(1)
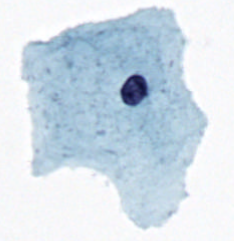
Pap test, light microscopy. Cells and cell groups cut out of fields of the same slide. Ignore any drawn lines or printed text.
This shows intermediate squamous cell(s).
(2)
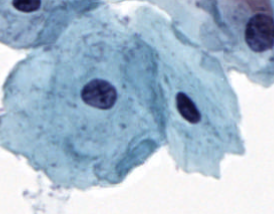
Intermediate squamous cell(s).